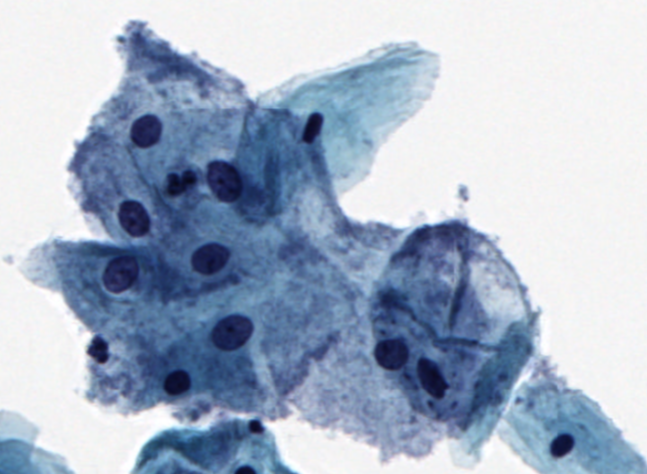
Papanicolaou-stained cervical cytology.
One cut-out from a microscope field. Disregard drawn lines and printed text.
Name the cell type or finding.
Gardnerella vaginalis.